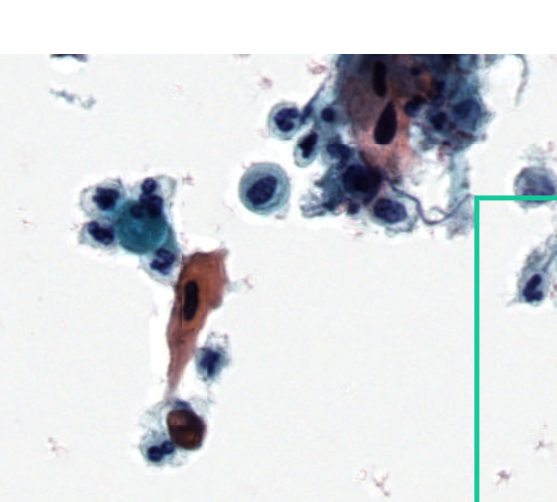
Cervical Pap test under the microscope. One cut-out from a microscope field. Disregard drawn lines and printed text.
Seen here: high-grade squamous intraepithelial lesion (HSIL) (category: epithelial cell abnormality, squamous).